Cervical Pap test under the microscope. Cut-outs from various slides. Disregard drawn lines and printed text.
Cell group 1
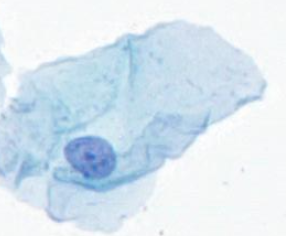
Finding: intermediate squamous cell(s)
Category: normal cellular component
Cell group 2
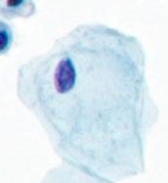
Finding: intermediate squamous cell(s)
Category: normal cellular component
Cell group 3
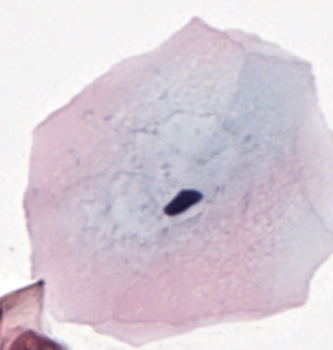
Finding: superficial squamous cell(s)
Category: normal cellular component
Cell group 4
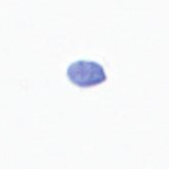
Finding: lymphocyte(s)
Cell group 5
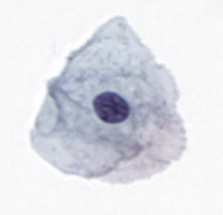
Finding: intermediate squamous cell(s)
Category: normal cellular component
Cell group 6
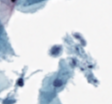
Finding: Trichomonas vaginalis
Category: organism
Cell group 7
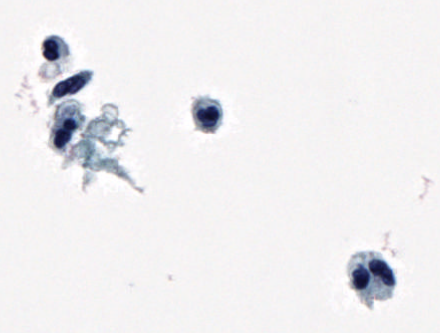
Finding: polymorphonuclear neutrophil(s)
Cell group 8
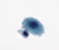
Finding: basal cell(s)
Category: normal cellular component